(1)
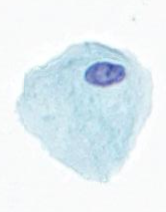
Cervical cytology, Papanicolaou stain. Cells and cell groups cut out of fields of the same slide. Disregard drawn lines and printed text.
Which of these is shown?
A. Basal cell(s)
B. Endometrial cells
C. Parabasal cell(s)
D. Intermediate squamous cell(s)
D. Intermediate squamous cell(s)
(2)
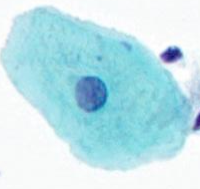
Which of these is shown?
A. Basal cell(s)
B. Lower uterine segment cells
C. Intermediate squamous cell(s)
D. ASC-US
C. Intermediate squamous cell(s)
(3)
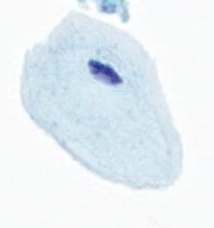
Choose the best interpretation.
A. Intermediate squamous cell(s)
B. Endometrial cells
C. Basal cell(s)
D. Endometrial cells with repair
A. Intermediate squamous cell(s)